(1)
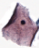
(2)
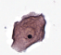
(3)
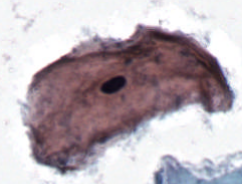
Cervical cytology, Papanicolaou stain.
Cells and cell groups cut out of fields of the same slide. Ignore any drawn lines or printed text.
{"image_1": "superficial squamous cell(s)", "image_2": "superficial squamous cell(s)", "image_3": "superficial squamous cell(s)"}